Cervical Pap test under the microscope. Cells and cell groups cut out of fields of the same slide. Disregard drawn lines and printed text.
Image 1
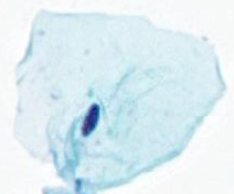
{"finding": "superficial squamous cell(s)", "category": "normal cellular component"}
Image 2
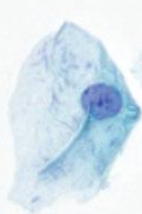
{"finding": "intermediate squamous cell(s)", "category": "normal cellular component"}
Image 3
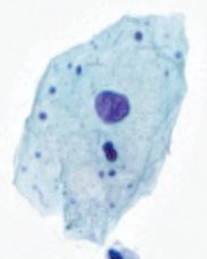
{"finding": "intermediate squamous cell(s)", "category": "normal cellular component"}
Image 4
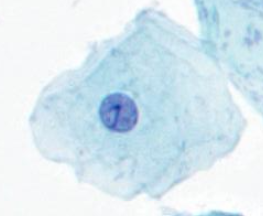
{"finding": "intermediate squamous cell(s)", "category": "normal cellular component"}
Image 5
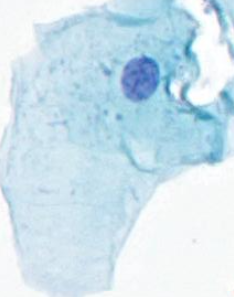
{"finding": "intermediate squamous cell(s)", "category": "normal cellular component"}
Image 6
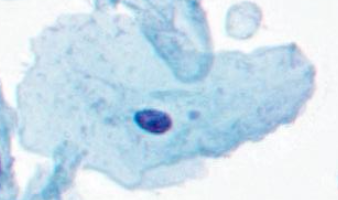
{"finding": "intermediate squamous cell(s)", "category": "normal cellular component"}
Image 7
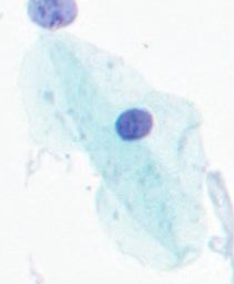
{"finding": "intermediate squamous cell(s)", "category": "normal cellular component"}
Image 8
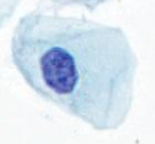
{"finding": "intermediate squamous cell(s)", "category": "normal cellular component"}